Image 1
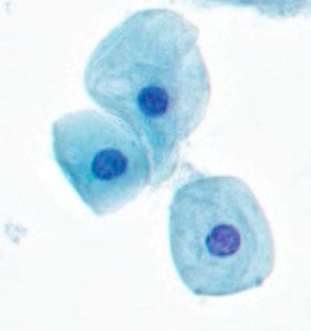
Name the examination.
Cervical cytology, Papanicolaou stain.
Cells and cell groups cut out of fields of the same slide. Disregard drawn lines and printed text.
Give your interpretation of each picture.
Seen here: squamous metaplasia (category: non-neoplastic finding).
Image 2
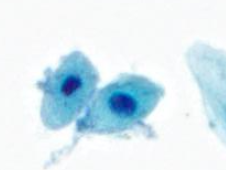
Read as squamous metaplasia.
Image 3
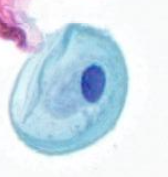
The finding here is intermediate squamous cell(s).
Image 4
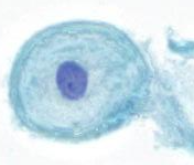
The finding here is intermediate squamous cell(s).